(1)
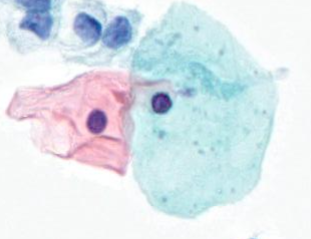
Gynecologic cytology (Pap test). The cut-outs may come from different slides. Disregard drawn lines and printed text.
Finding: superficial squamous cell(s)
Category: normal cellular component
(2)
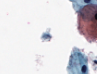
Finding: Trichomonas vaginalis
Category: organism
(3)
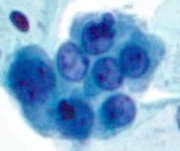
Finding: squamous metaplasia
Category: non-neoplastic finding
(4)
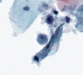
Finding: Trichomonas vaginalis
Category: organism
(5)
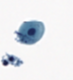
Finding: squamous metaplasia
Category: non-neoplastic finding